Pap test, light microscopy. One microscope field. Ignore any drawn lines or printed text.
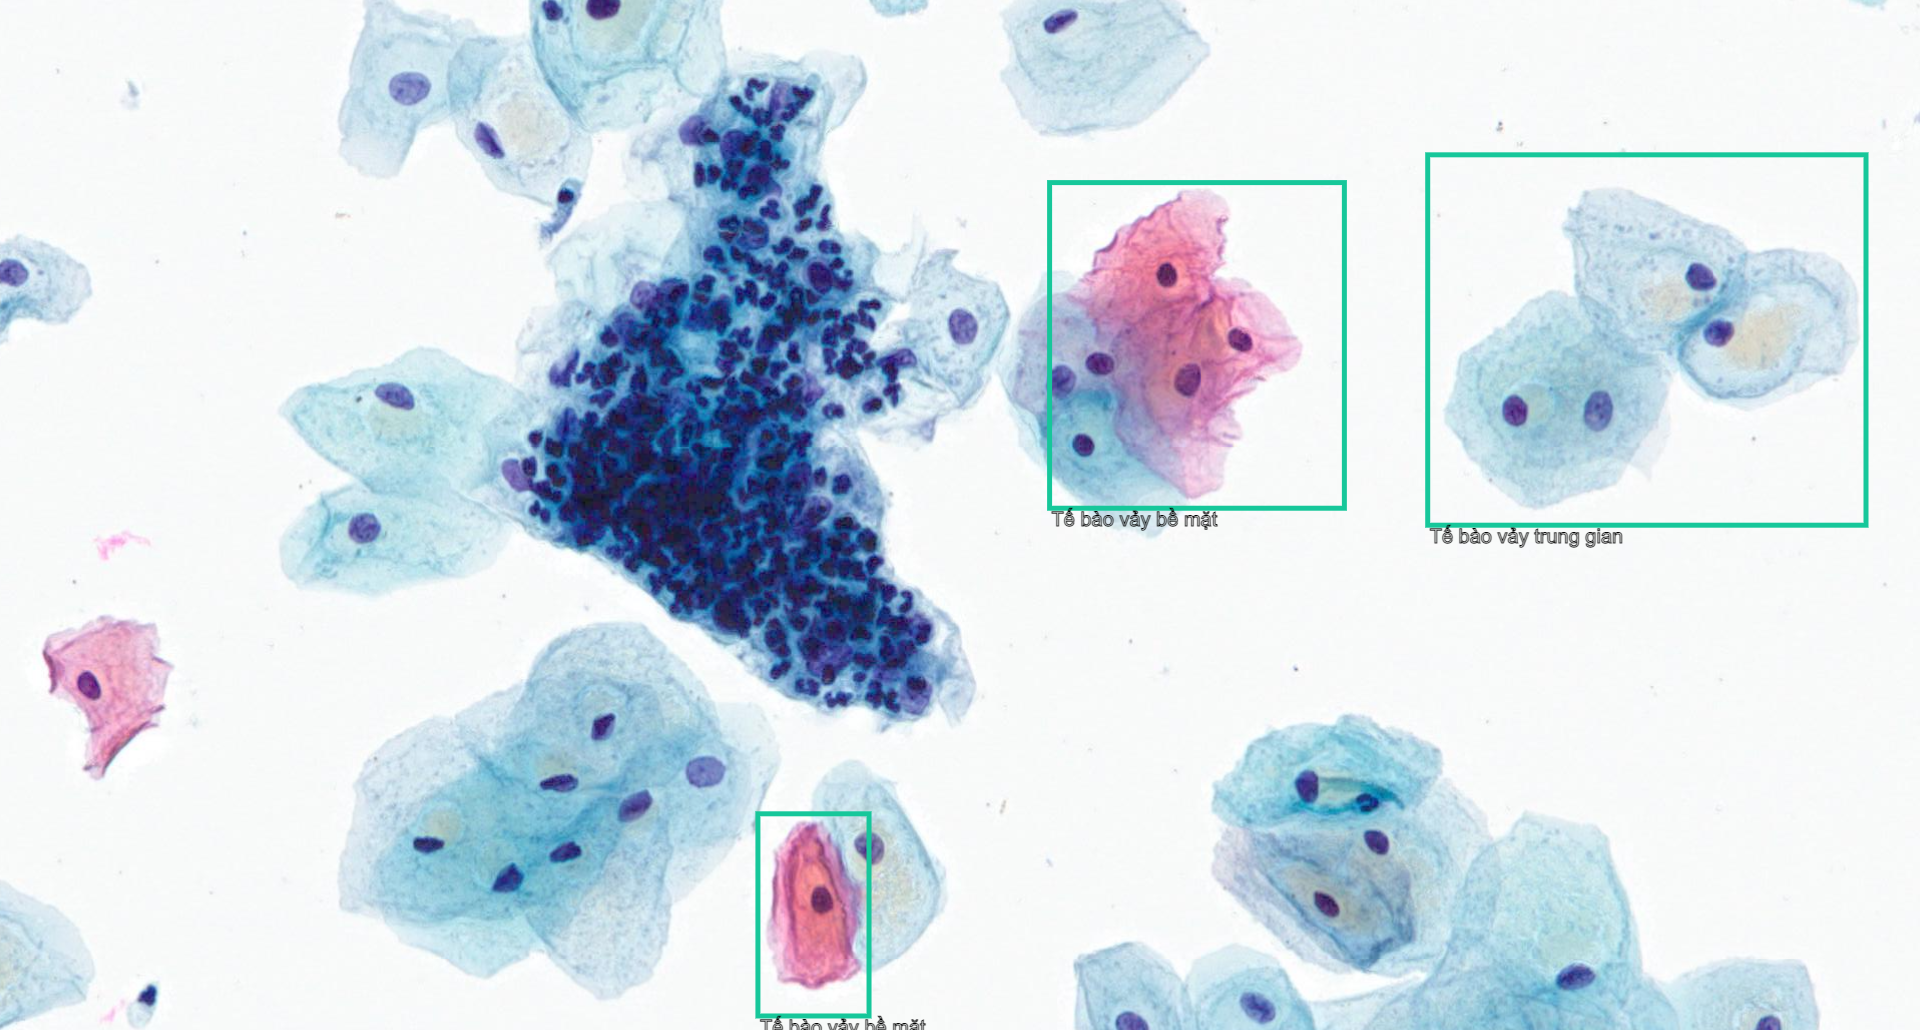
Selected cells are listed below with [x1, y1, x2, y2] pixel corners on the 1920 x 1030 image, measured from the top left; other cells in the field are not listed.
Superficial squamous cell(s) at [26, 595, 205, 788]
Neutrophil(s) at [517, 277, 997, 718]
Superficial squamous cell(s) at [758, 814, 869, 1016]
Superficial squamous cell(s) at [1050, 183, 1344, 508]
Intermediate squamous cell(s) at [1428, 155, 1866, 525]